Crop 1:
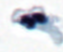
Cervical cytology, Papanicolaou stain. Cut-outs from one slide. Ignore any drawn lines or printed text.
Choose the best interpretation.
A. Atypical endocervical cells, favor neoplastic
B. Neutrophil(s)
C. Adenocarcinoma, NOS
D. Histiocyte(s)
B. Neutrophil(s)
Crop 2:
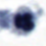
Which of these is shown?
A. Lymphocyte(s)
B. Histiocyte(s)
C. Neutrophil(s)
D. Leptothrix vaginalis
C. Neutrophil(s)
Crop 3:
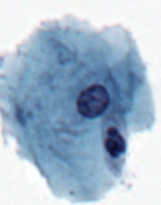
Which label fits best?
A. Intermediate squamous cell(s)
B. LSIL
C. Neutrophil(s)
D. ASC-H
A. Intermediate squamous cell(s)